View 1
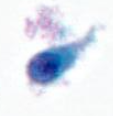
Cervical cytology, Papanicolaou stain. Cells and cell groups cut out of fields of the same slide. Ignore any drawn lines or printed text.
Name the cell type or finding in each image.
Seen here: squamous metaplasia (category: non-neoplastic finding).
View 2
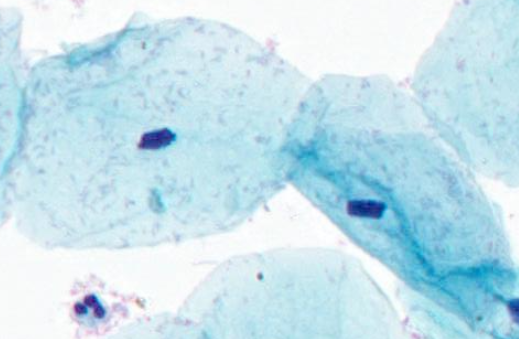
Superficial squamous cell(s).
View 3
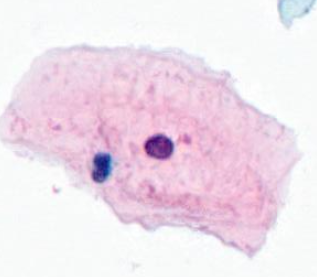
The finding here is superficial squamous cell(s).
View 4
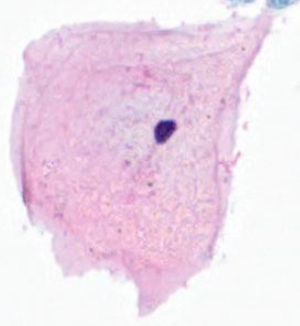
Read as superficial squamous cell(s).
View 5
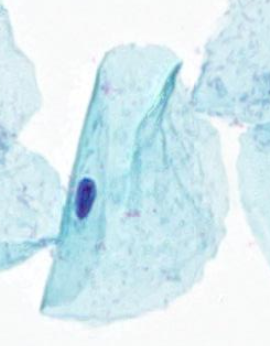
This shows superficial squamous cell(s).
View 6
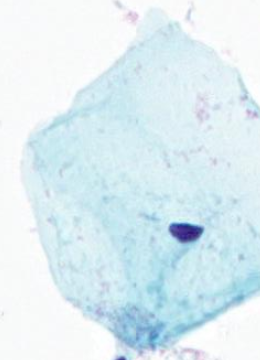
The finding here is superficial squamous cell(s).